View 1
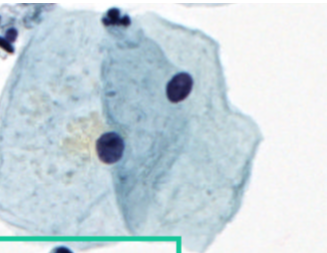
Gynecologic cytology (Pap test).
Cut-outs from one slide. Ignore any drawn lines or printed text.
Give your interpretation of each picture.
Read as superficial squamous cell(s).
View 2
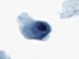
Atypical squamous cells of undetermined significance (ASC-US). Category: epithelial cell abnormality, squamous.
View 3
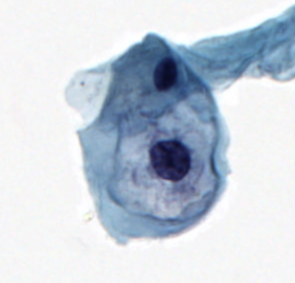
This shows low-grade squamous intraepithelial lesion (LSIL).